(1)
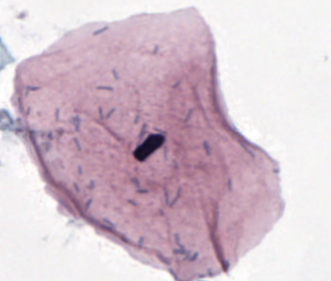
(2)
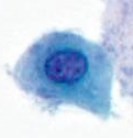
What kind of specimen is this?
Cervical cytology, Papanicolaou stain.
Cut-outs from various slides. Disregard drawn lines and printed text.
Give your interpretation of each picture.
Image 1: superficial squamous cell(s)
Image 2: parabasal cell(s)